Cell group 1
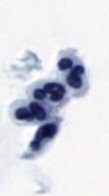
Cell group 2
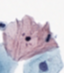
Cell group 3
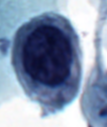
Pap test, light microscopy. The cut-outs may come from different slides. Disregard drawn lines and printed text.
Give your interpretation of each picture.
Cell group 1: neutrophil(s)
Cell group 2: superficial squamous cell(s)
Cell group 3: HSIL